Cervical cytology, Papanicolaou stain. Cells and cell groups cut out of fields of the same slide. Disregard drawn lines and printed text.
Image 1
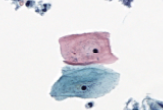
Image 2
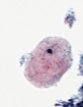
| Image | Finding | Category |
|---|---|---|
| 1 | superficial squamous cell(s) | normal cellular component |
| 2 | superficial squamous cell(s) | normal cellular component |